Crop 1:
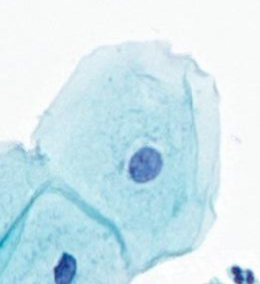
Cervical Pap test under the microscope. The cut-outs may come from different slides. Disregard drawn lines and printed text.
Finding: intermediate squamous cell(s)
Category: normal cellular component
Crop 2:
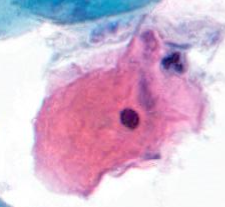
Finding: superficial squamous cell(s)
Category: normal cellular component
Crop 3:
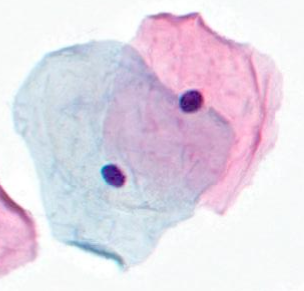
Finding: superficial squamous cell(s)
Category: normal cellular component
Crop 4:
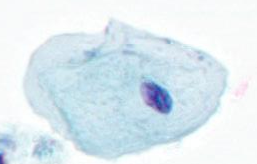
Finding: intermediate squamous cell(s)
Category: normal cellular component
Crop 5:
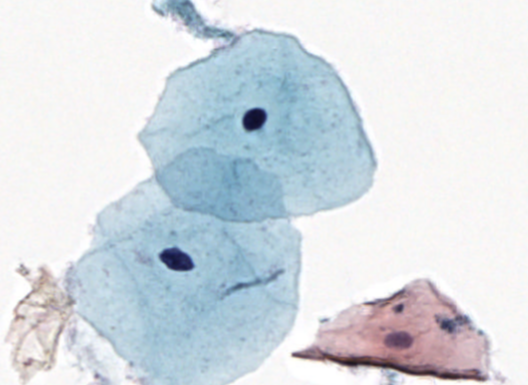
Finding: intermediate squamous cell(s)
Category: normal cellular component